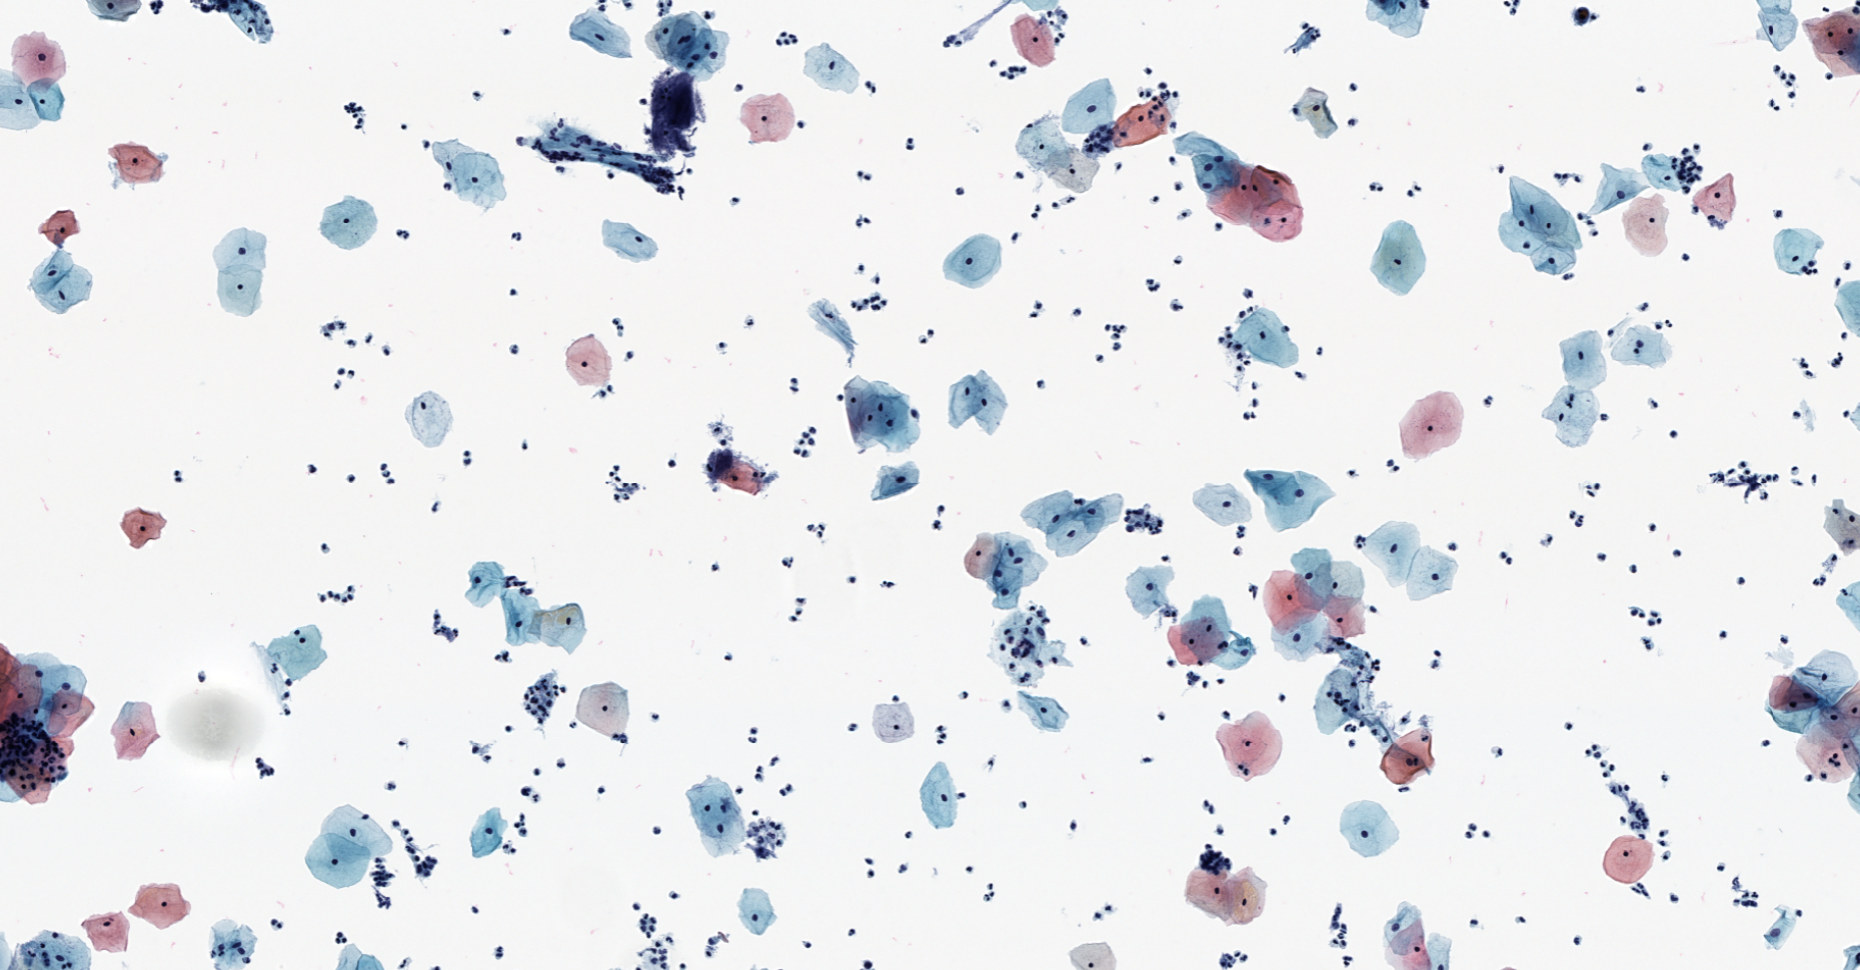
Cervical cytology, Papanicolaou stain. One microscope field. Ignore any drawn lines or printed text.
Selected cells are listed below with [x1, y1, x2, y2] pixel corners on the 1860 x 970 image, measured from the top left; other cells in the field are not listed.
Intermediate squamous cell(s) at [844, 454, 946, 511]